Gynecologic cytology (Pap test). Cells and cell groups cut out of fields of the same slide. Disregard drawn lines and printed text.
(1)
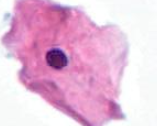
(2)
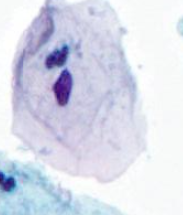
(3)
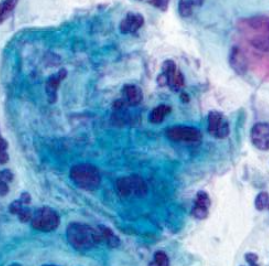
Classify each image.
Image 1: superficial squamous cell(s)
Image 2: superficial squamous cell(s)
Image 3: shift in flora suggestive of bacterial vaginosis